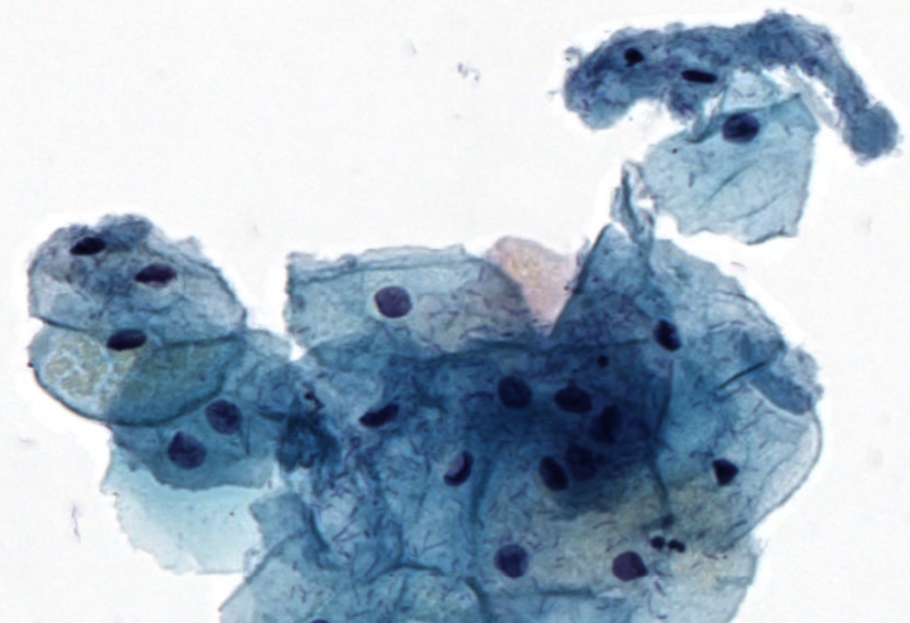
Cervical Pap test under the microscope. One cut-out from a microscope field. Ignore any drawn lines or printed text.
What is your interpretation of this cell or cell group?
Seen here: intermediate squamous cell(s) (category: normal cellular component).